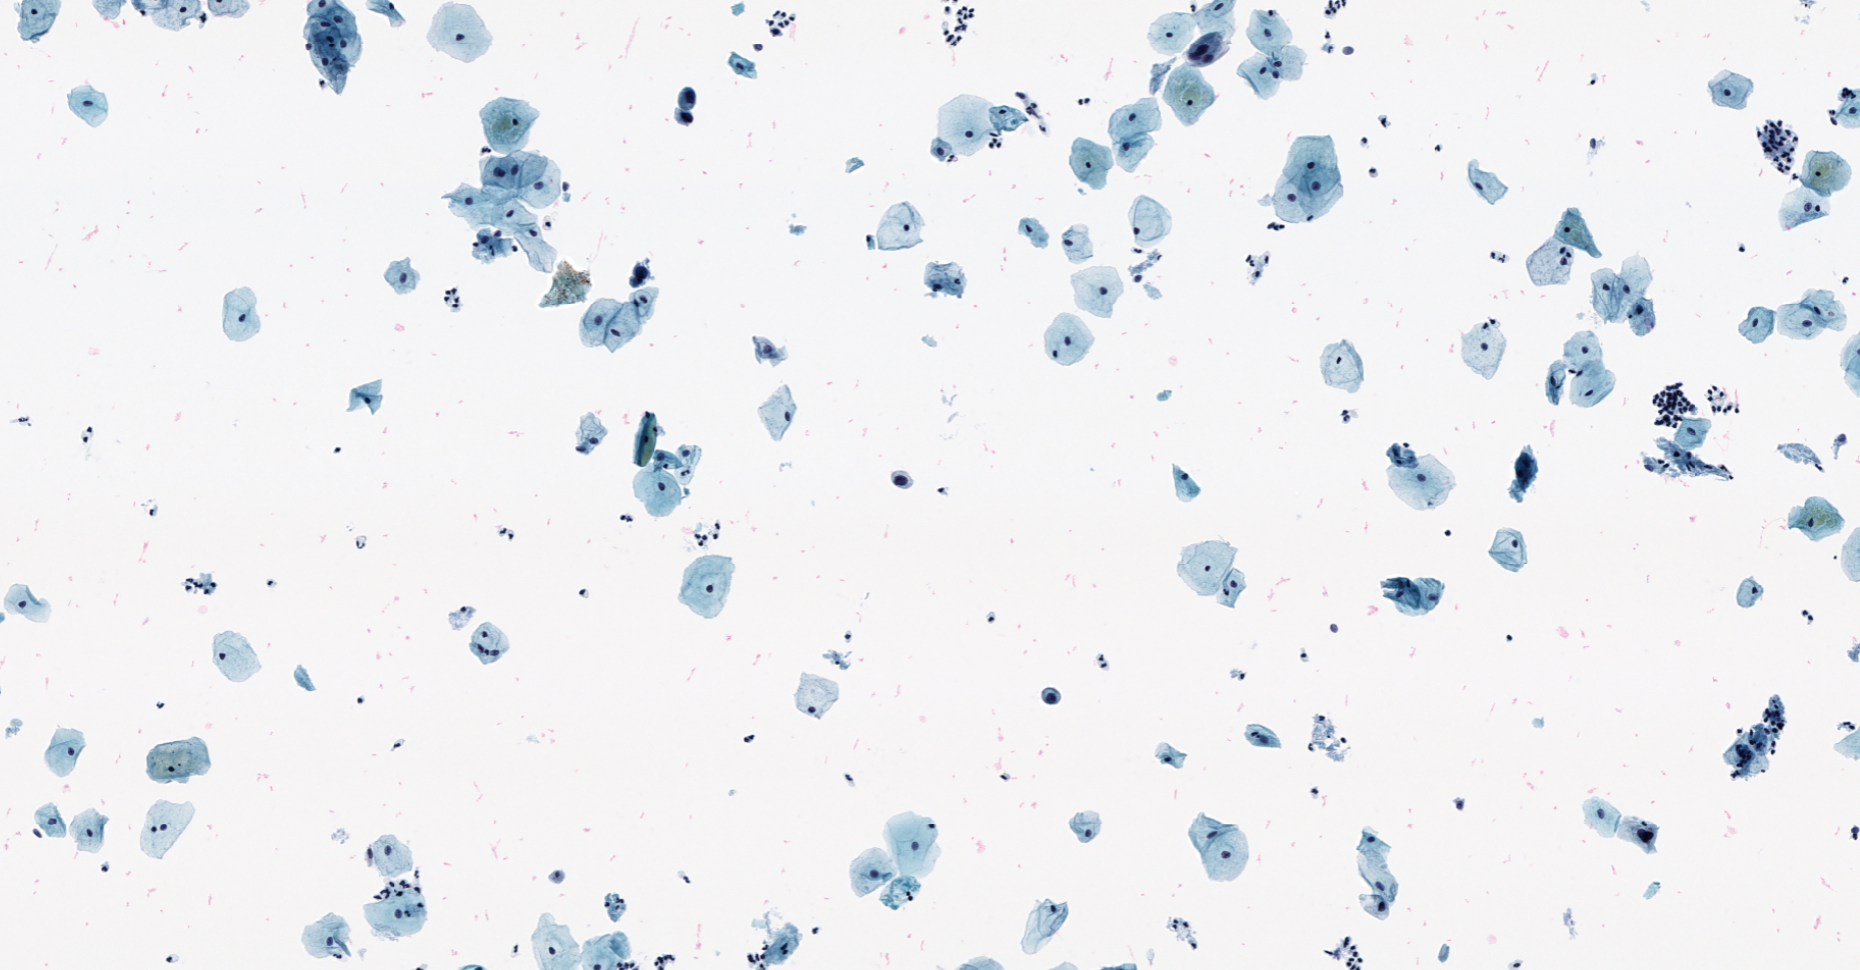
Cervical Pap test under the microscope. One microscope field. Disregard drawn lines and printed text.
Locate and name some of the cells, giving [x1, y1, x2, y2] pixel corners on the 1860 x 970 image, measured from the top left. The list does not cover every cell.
1. ASC-H: [861, 459, 943, 501]
2. ASC-H: [1014, 663, 1099, 724]